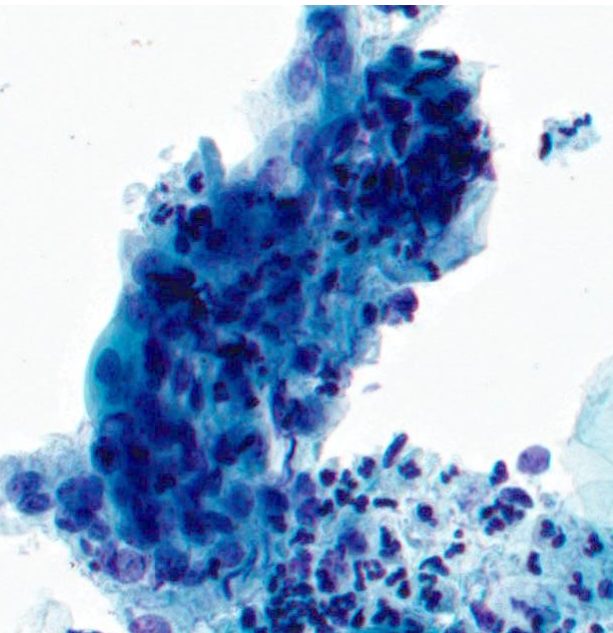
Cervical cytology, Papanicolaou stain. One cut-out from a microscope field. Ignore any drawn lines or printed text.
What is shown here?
Low-grade squamous intraepithelial lesion (LSIL).